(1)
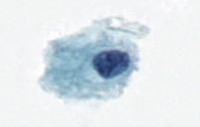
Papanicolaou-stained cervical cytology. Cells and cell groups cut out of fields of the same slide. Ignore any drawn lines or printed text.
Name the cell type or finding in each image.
Interpretation: intermediate squamous cell(s).
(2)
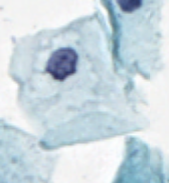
Intermediate squamous cell(s).
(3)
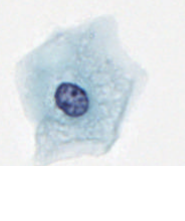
Intermediate squamous cell(s).
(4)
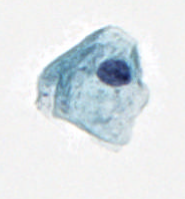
This shows intermediate squamous cell(s).
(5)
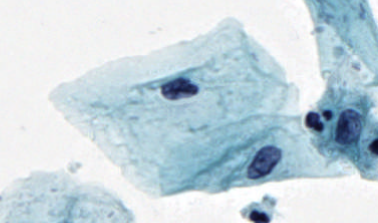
The finding here is intermediate squamous cell(s).
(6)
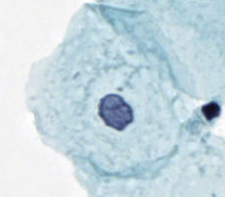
Seen here: intermediate squamous cell(s) (category: normal cellular component).
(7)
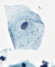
Intermediate squamous cell(s).
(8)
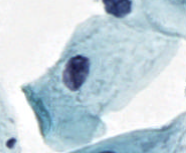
Interpretation: intermediate squamous cell(s).